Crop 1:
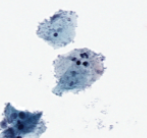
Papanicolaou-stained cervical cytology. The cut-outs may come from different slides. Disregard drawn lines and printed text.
Gardnerella vaginalis. Category: organism.
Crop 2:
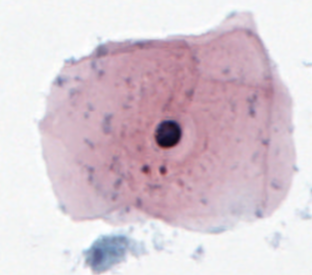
Superficial squamous cell(s). Category: normal cellular component.
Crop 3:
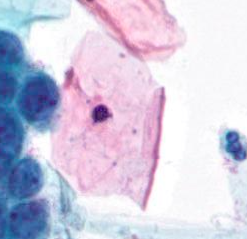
Seen here: superficial squamous cell(s) (category: normal cellular component).
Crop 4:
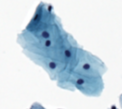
Seen here: intermediate squamous cell(s) (category: normal cellular component).
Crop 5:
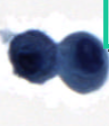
Parabasal cell(s).